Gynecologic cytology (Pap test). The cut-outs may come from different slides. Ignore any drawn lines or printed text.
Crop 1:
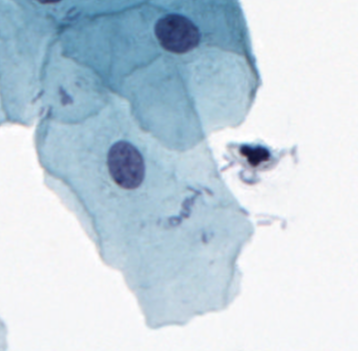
The finding here is intermediate squamous cell(s).
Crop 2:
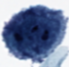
Seen here: shift in flora suggestive of bacterial vaginosis (category: organism).
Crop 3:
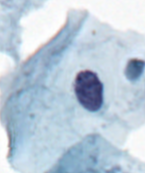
Interpretation: intermediate squamous cell(s).
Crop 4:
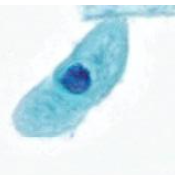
Read as squamous metaplasia.
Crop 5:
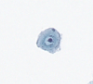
Read as squamous cell(s) with a perinuclear halo.